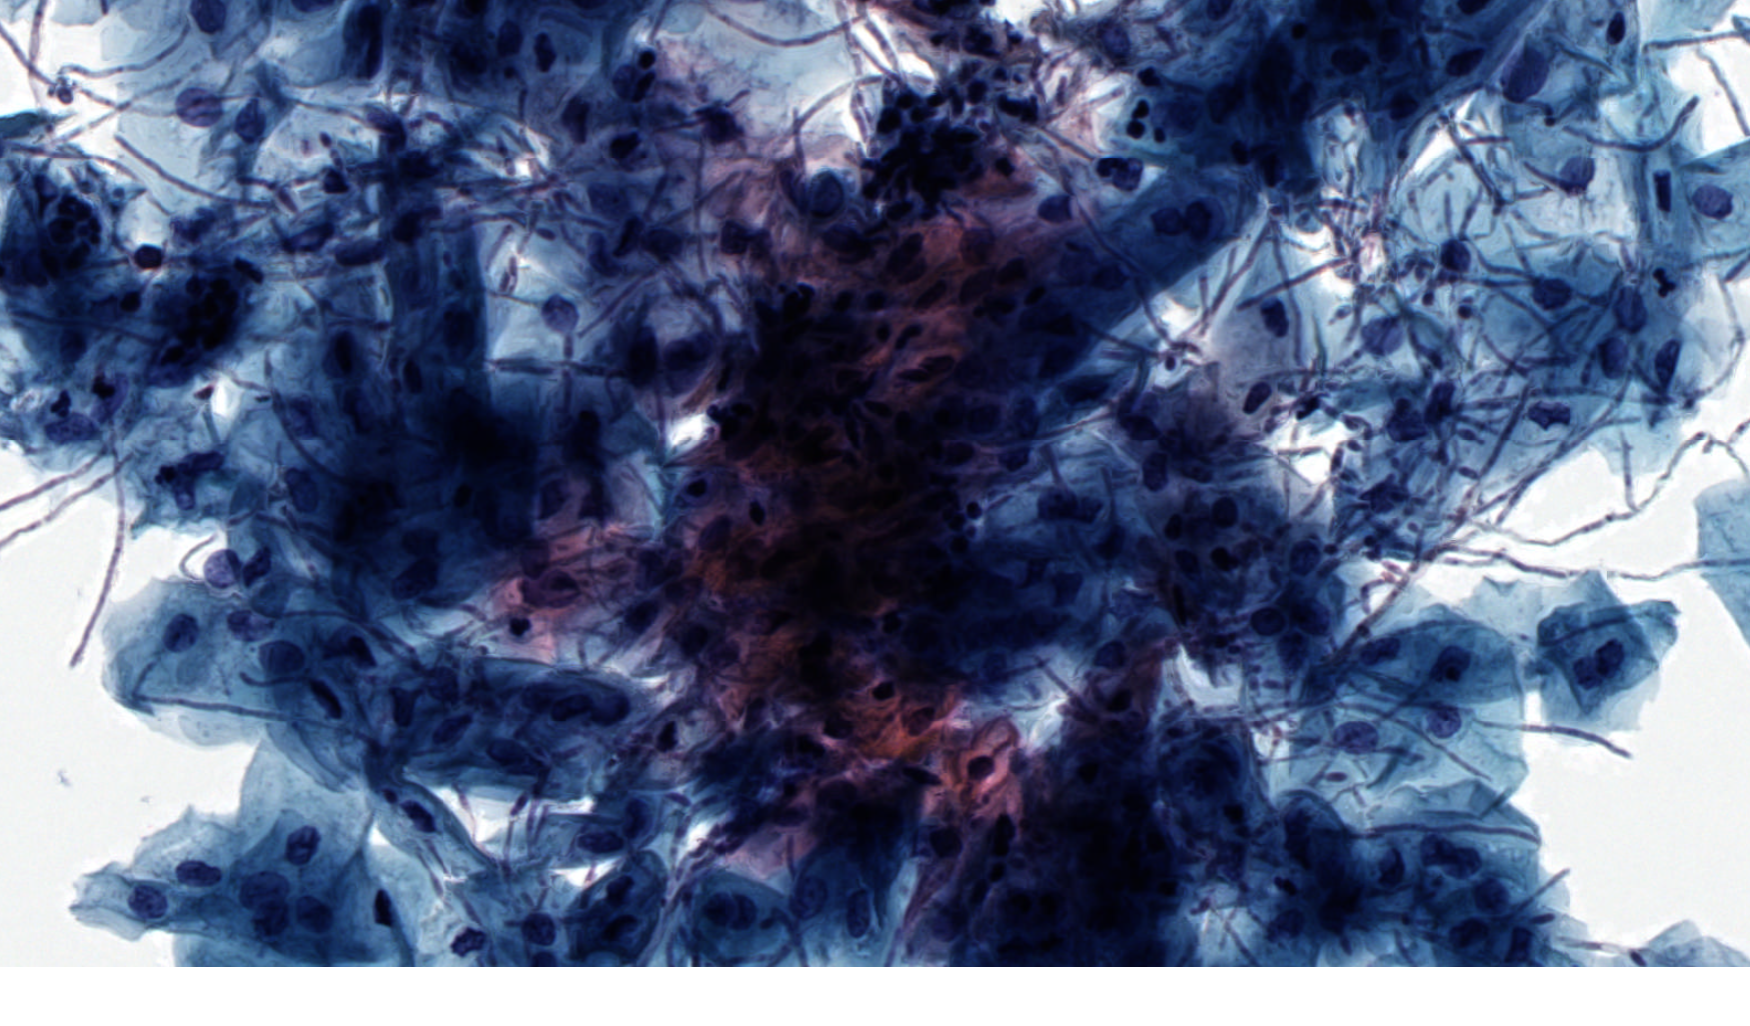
Pap test, light microscopy.
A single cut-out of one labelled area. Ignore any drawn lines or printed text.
Finding: Candida spp.
Category: organism